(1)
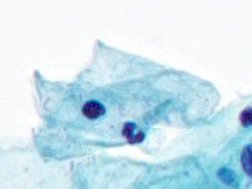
Gynecologic cytology (Pap test).
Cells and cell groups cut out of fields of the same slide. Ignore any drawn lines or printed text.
Finding: atypical squamous cells of undetermined significance (ASC-US)
Category: epithelial cell abnormality, squamous
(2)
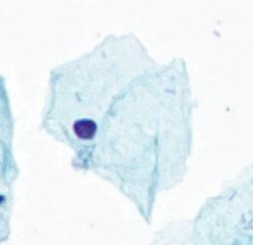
Finding: atypical squamous cells of undetermined significance (ASC-US)
Category: epithelial cell abnormality, squamous